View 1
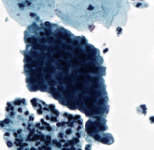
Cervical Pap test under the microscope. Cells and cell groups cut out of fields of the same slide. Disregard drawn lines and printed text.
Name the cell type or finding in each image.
Endocervical glandular cell(s).
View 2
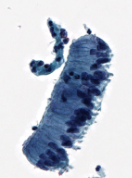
Endocervical glandular cell(s).